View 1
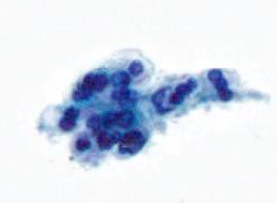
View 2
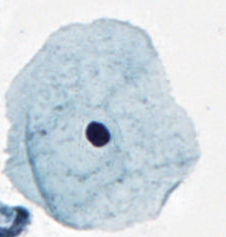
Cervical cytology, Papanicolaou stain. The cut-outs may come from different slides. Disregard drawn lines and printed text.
View 1: neutrophil(s)
View 2: superficial squamous cell(s)